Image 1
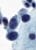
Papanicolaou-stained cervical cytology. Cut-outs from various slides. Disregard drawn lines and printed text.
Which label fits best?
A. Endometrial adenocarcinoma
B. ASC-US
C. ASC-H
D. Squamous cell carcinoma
C. ASC-H
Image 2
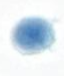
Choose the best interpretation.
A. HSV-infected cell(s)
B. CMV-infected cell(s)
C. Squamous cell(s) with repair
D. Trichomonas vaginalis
D. Trichomonas vaginalis
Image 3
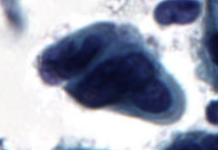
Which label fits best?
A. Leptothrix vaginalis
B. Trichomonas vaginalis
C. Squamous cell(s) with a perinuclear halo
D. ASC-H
D. ASC-H